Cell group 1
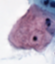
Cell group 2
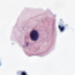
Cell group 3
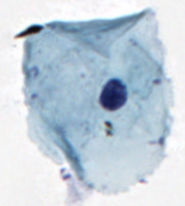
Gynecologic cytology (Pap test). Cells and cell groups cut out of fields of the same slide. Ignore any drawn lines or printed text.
Cell group 1: superficial squamous cell(s)
Cell group 2: superficial squamous cell(s)
Cell group 3: intermediate squamous cell(s)